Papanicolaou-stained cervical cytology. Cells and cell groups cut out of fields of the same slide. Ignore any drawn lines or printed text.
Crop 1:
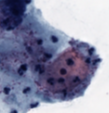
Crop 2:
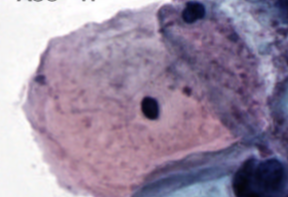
Crop 1: shift in flora suggestive of bacterial vaginosis
Crop 2: superficial squamous cell(s)